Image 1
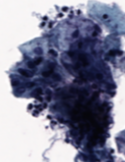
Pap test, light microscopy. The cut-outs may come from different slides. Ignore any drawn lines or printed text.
The finding here is squamous cell(s) with repair.
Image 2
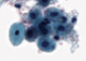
This shows parabasal cell(s).
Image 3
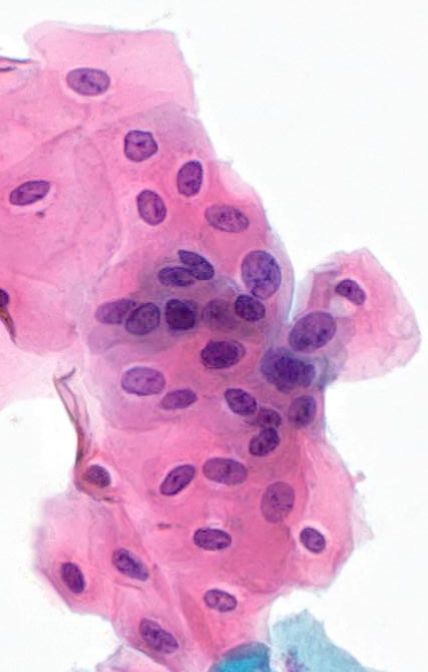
ASC-US.